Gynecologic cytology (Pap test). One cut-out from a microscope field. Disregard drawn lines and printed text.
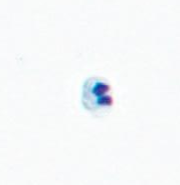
{"finding": "neutrophil(s)"}